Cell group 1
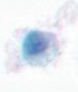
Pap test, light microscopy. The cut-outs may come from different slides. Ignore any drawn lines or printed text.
Read as Trichomonas vaginalis.
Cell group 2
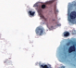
Interpretation: Trichomonas vaginalis.
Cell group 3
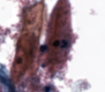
Interpretation: Gardnerella vaginalis.
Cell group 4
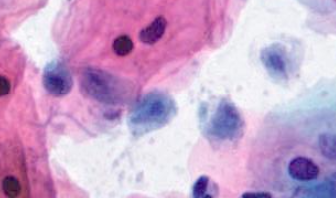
Trichomonas vaginalis. Category: organism.
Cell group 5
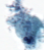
The finding here is Gardnerella vaginalis.
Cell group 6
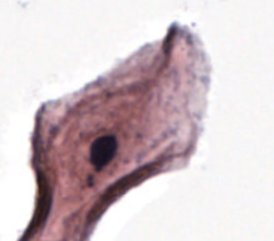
Superficial squamous cell(s).